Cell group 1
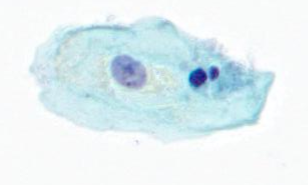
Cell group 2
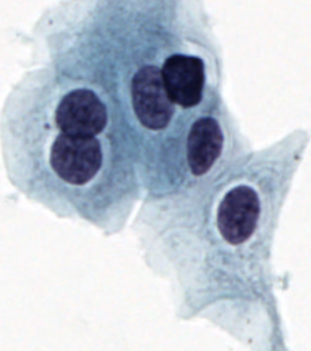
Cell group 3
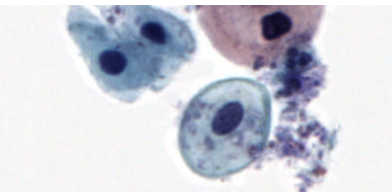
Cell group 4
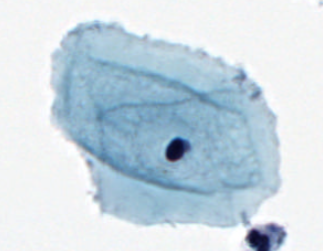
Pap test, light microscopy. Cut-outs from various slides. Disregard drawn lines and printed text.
Cell group 1: intermediate squamous cell(s)
Cell group 2: low-grade squamous intraepithelial lesion (LSIL)
Cell group 3: parabasal cell(s)
Cell group 4: superficial squamous cell(s)